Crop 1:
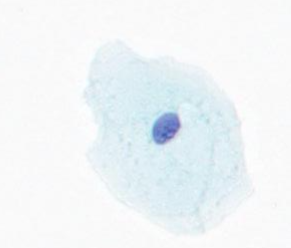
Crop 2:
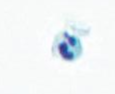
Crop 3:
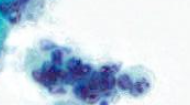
Papanicolaou-stained cervical cytology.
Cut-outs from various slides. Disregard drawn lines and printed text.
{"crop_1": "intermediate squamous cell(s)", "crop_2": "neutrophil(s)", "crop_3": "neutrophil(s)"}